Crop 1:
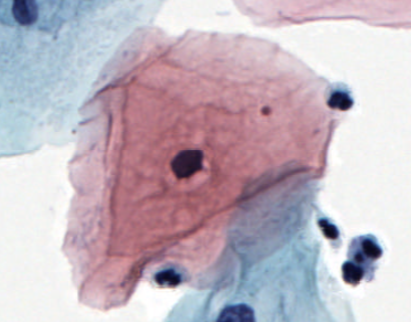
Pap test, light microscopy.
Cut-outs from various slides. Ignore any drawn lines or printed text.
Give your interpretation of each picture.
Interpretation: superficial squamous cell(s).
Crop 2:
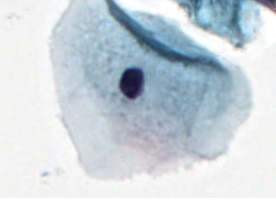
The finding here is intermediate squamous cell(s).
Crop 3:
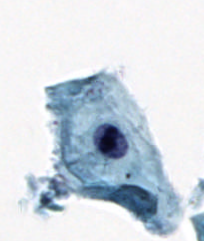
Intermediate squamous cell(s).
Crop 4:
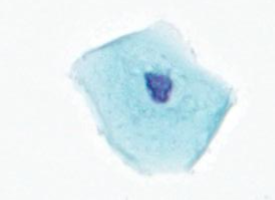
The finding here is superficial squamous cell(s).